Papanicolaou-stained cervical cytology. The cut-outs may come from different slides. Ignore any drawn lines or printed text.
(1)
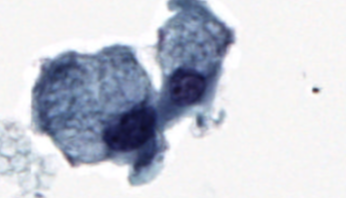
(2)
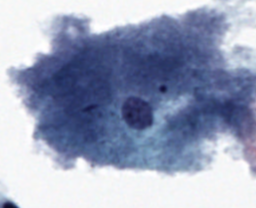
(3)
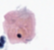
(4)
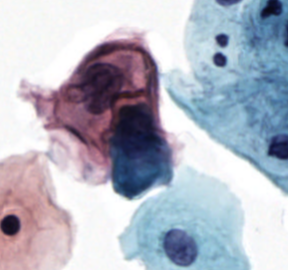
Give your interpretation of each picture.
Image 1: endocervical glandular cell(s)
Image 2: Gardnerella vaginalis (shift in flora suggestive of bacterial vaginosis)
Image 3: superficial squamous cell(s)
Image 4: low-grade squamous intraepithelial lesion (LSIL)